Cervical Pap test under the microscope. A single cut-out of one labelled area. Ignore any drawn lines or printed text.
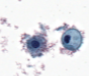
{"finding": "squamous metaplasia", "category": "non-neoplastic finding"}